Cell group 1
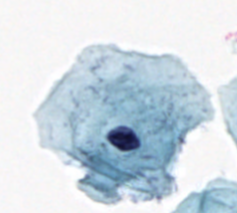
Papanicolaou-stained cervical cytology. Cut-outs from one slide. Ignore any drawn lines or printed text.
{"finding": "intermediate squamous cell(s)", "category": "normal cellular component"}
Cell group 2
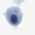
{"finding": "parabasal cell(s)", "category": "normal cellular component"}
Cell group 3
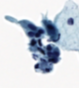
{"finding": "squamous metaplasia", "category": "non-neoplastic finding"}
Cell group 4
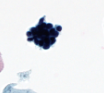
{"finding": "endocervical cell(s)", "category": "normal cellular component"}